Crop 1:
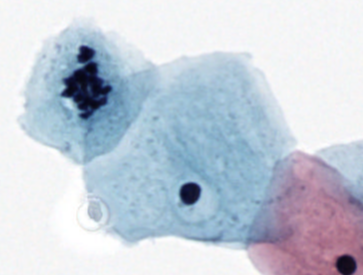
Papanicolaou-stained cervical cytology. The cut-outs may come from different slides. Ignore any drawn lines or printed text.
{"finding": "superficial squamous cell(s)", "category": "normal cellular component"}
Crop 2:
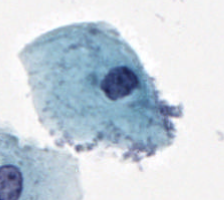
{"finding": "intermediate squamous cell(s)", "category": "normal cellular component"}
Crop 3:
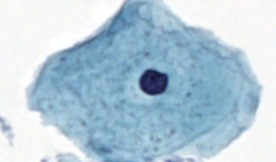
{"finding": "intermediate squamous cell(s)", "category": "normal cellular component"}
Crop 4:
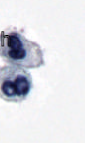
{"finding": "neutrophil(s)"}
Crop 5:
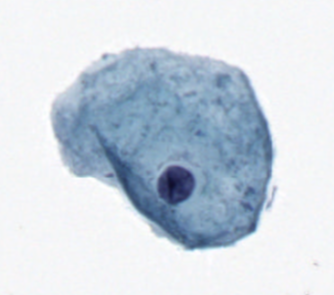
{"finding": "intermediate squamous cell(s)", "category": "normal cellular component"}
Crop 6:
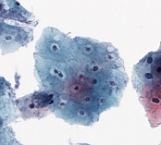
{"finding": "squamous cell(s) with a perinuclear halo"}
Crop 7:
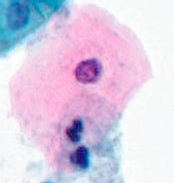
{"finding": "superficial squamous cell(s)", "category": "normal cellular component"}
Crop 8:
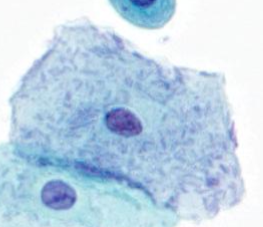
{"finding": "Gardnerella vaginalis", "category": "organism"}